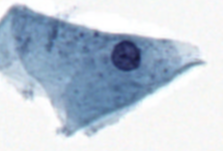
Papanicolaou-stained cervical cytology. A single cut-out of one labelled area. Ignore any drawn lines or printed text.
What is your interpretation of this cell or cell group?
Seen here: intermediate squamous cell(s) (category: normal cellular component).